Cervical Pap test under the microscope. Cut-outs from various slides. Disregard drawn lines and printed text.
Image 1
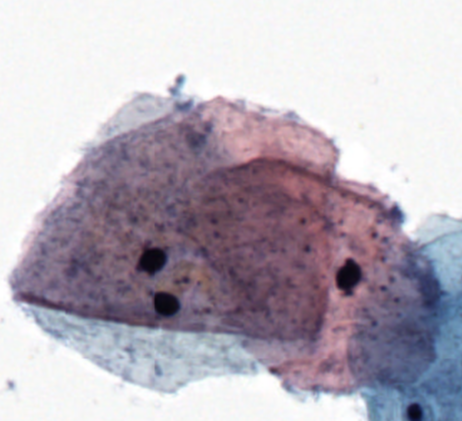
The finding here is superficial squamous cell(s).
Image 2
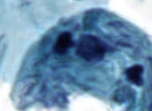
The finding here is intermediate squamous cell(s).
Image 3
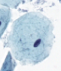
This shows intermediate squamous cell(s).